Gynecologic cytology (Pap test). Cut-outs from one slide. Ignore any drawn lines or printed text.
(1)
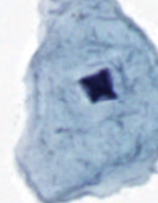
Read as superficial squamous cell(s).
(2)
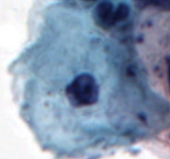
Interpretation: superficial squamous cell(s).
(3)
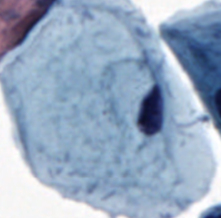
This shows superficial squamous cell(s).
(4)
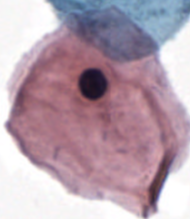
This shows superficial squamous cell(s).